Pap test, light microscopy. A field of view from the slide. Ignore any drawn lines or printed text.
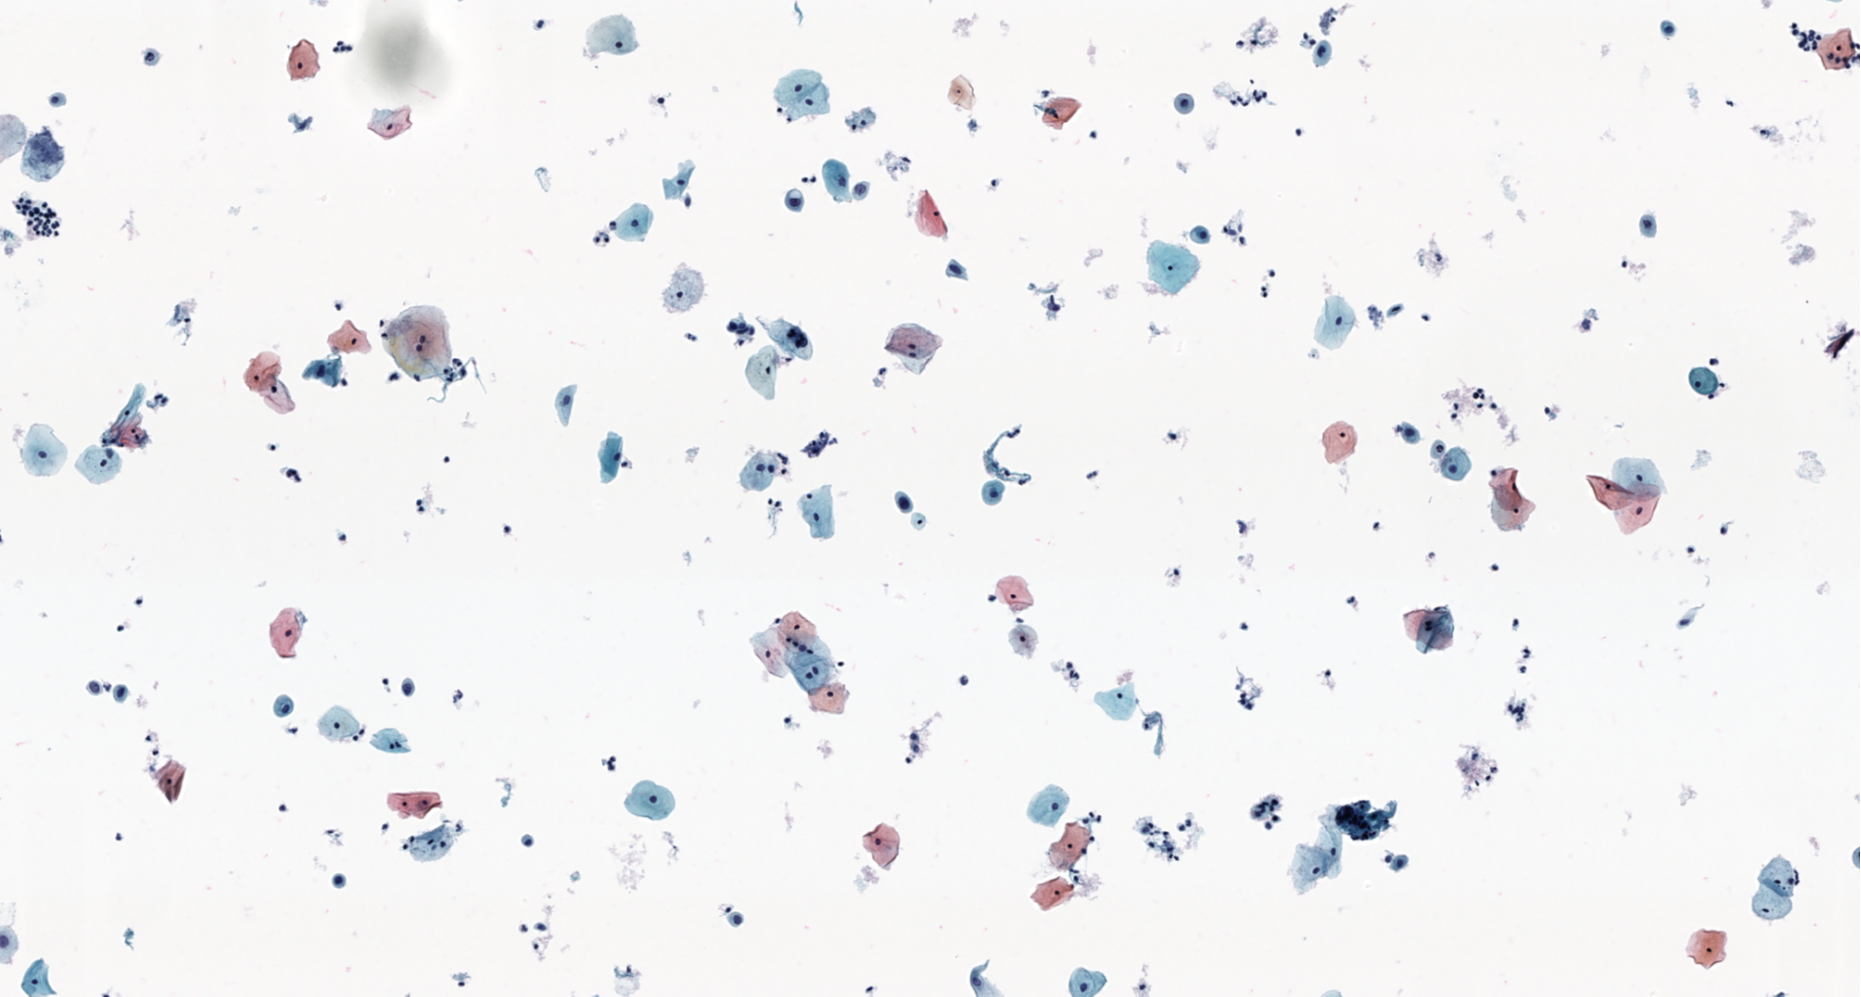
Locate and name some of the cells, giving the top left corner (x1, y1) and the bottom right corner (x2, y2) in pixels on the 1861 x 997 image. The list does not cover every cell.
- x1=364, y1=664, x2=451, y2=719: high-grade squamous intraepithelial lesion (HSIL)
- x1=837, y1=171, x2=882, y2=208: high-grade squamous intraepithelial lesion (HSIL)
- x1=871, y1=471, x2=944, y2=537: high-grade squamous intraepithelial lesion (HSIL)
- x1=917, y1=243, x2=999, y2=301: LSIL
- x1=987, y1=807, x2=1135, y2=917: superficial squamous cell(s)
- x1=1384, y1=413, x2=1434, y2=458: LSIL